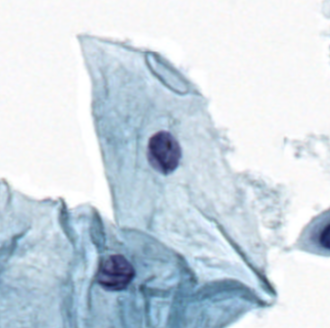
Gynecologic cytology (Pap test).
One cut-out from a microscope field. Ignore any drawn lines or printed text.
Finding: intermediate squamous cell(s)
Category: normal cellular component